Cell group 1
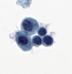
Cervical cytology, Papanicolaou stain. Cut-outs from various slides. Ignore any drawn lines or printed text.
ASC-H. Category: epithelial cell abnormality, squamous.
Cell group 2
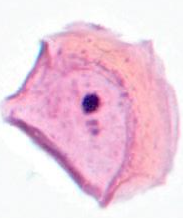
Interpretation: superficial squamous cell(s).
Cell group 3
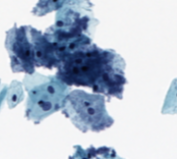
The finding here is shift in flora suggestive of bacterial vaginosis.
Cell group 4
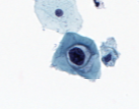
Seen here: LSIL (category: epithelial cell abnormality, squamous).
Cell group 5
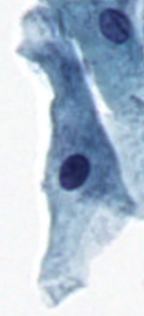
Superficial squamous cell(s).